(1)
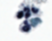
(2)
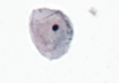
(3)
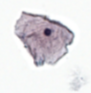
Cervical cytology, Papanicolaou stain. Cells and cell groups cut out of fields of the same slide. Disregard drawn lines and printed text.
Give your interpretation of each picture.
Image 1: neutrophil(s)
Image 2: superficial squamous cell(s)
Image 3: superficial squamous cell(s)